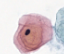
Cervical cytology, Papanicolaou stain.
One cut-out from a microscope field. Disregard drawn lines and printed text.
Finding: superficial squamous cell(s)
Category: normal cellular component